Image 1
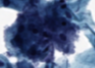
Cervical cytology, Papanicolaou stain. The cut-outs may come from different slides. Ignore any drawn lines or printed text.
Finding: shift in flora suggestive of bacterial vaginosis
Category: organism
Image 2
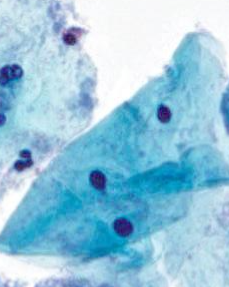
Finding: shift in flora suggestive of bacterial vaginosis
Category: organism
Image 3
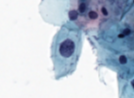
Finding: low-grade squamous intraepithelial lesion (LSIL)
Category: epithelial cell abnormality, squamous
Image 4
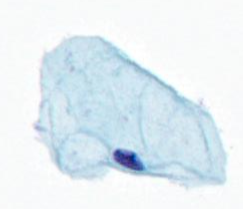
Finding: superficial squamous cell(s)
Category: normal cellular component
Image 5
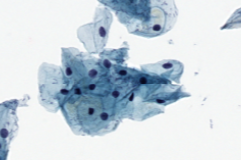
Finding: intermediate squamous cell(s)
Category: normal cellular component
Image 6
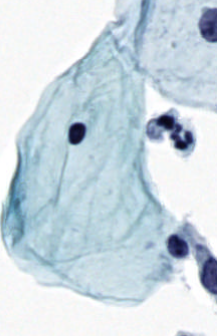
Finding: superficial squamous cell(s)
Category: normal cellular component
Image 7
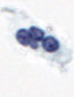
Finding: neutrophil(s)
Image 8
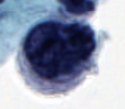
Finding: high-grade squamous intraepithelial lesion (HSIL)
Category: epithelial cell abnormality, squamous